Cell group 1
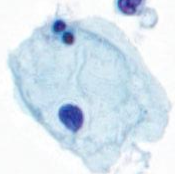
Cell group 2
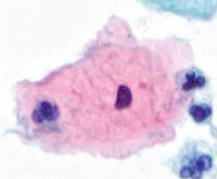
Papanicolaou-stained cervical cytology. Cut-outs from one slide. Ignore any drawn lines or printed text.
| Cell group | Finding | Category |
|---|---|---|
| 1 | intermediate squamous cell(s) | normal cellular component |
| 2 | superficial squamous cell(s) | normal cellular component |